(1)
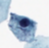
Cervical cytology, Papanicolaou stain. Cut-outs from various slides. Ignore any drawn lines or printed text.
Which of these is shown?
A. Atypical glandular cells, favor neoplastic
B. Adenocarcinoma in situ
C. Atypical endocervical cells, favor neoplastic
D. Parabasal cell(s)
D. Parabasal cell(s)
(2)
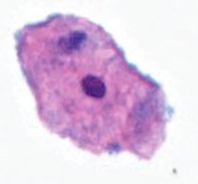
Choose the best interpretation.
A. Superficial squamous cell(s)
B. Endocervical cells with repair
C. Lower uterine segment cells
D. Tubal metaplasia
A. Superficial squamous cell(s)